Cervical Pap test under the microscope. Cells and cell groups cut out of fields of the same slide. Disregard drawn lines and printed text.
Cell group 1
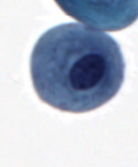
This shows squamous metaplasia.
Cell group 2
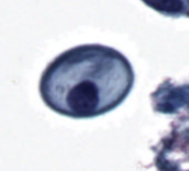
Seen here: atypical squamous cells of undetermined significance (ASC-US) (category: epithelial cell abnormality, squamous).
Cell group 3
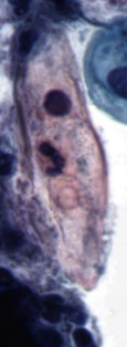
Interpretation: superficial squamous cell(s).